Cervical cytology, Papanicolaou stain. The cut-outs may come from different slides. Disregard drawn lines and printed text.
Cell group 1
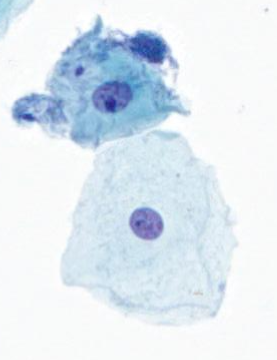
Finding: intermediate squamous cell(s)
Category: normal cellular component
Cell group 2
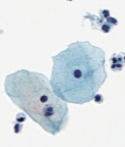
Finding: intermediate squamous cell(s)
Category: normal cellular component